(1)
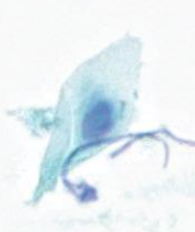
Cervical Pap test under the microscope.
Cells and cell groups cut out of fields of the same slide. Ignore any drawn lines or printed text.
{"finding": "squamous metaplasia", "category": "non-neoplastic finding"}
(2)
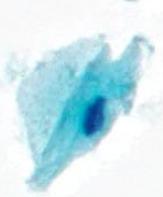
{"finding": "intermediate squamous cell(s)", "category": "normal cellular component"}
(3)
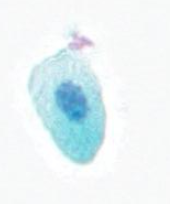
{"finding": "squamous metaplasia", "category": "non-neoplastic finding"}
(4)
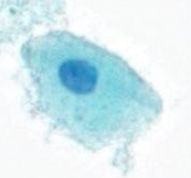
{"finding": "squamous metaplasia", "category": "non-neoplastic finding"}
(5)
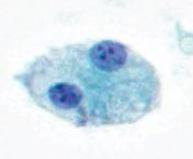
{"finding": "squamous metaplasia", "category": "non-neoplastic finding"}
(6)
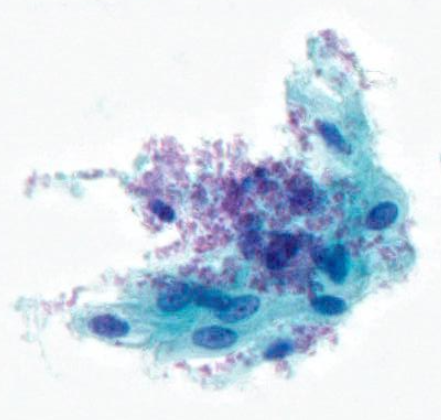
{"finding": "squamous metaplasia", "category": "non-neoplastic finding"}
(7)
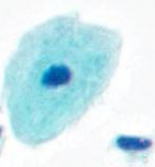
{"finding": "squamous metaplasia", "category": "non-neoplastic finding"}
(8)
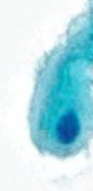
{"finding": "squamous metaplasia", "category": "non-neoplastic finding"}